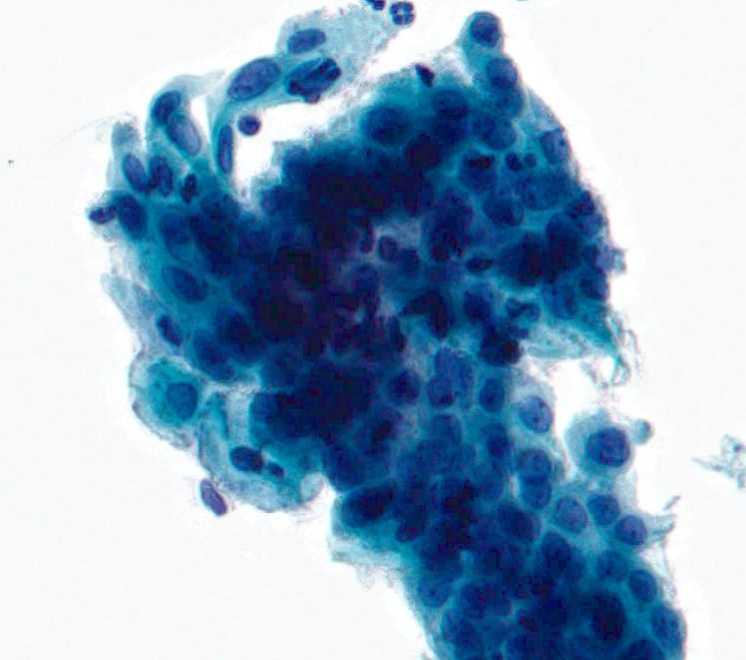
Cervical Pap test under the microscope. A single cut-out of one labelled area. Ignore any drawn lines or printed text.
This shows endocervical cell(s).